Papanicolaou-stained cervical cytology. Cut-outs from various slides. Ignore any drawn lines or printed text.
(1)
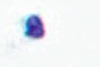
Finding: neutrophil(s)
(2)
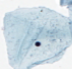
Finding: superficial squamous cell(s)
Category: normal cellular component
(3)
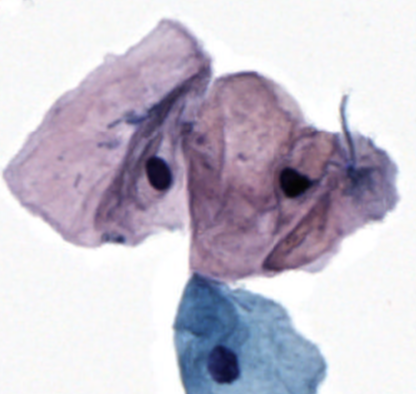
Finding: superficial squamous cell(s)
Category: normal cellular component
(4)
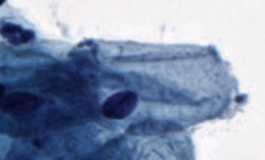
Finding: intermediate squamous cell(s)
Category: normal cellular component
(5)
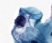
Finding: low-grade squamous intraepithelial lesion (LSIL)
Category: epithelial cell abnormality, squamous
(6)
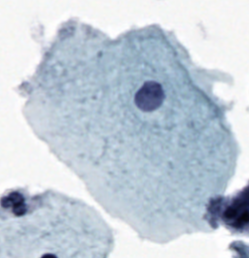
Finding: intermediate squamous cell(s)
Category: normal cellular component
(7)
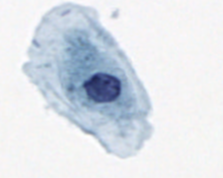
Finding: intermediate squamous cell(s)
Category: normal cellular component
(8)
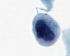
Finding: ASC-H
Category: epithelial cell abnormality, squamous